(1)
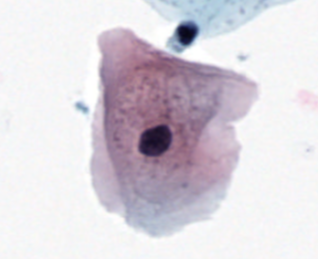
Pap test, light microscopy.
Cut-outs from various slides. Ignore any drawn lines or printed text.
Finding: intermediate squamous cell(s)
Category: normal cellular component
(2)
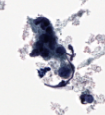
Finding: HSIL
Category: epithelial cell abnormality, squamous
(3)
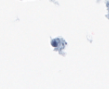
Finding: Trichomonas vaginalis
Category: organism
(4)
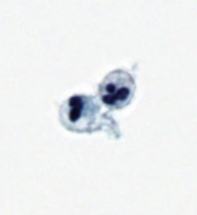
Finding: neutrophil(s)
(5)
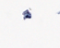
Finding: neutrophil(s)
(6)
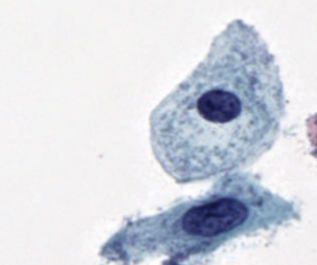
Finding: LSIL
Category: epithelial cell abnormality, squamous
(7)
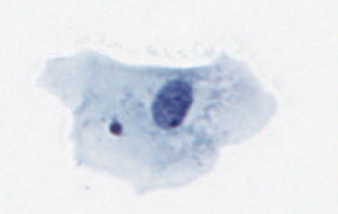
Finding: intermediate squamous cell(s)
Category: normal cellular component
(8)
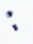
Finding: neutrophil(s)